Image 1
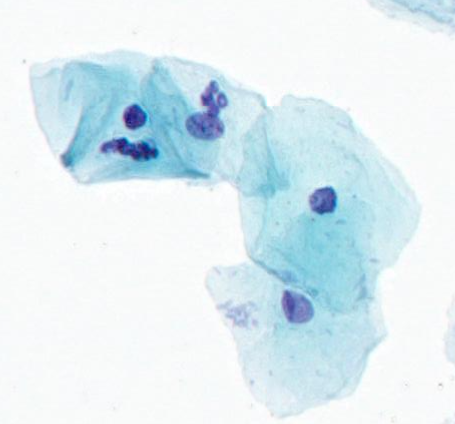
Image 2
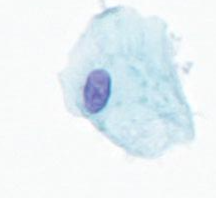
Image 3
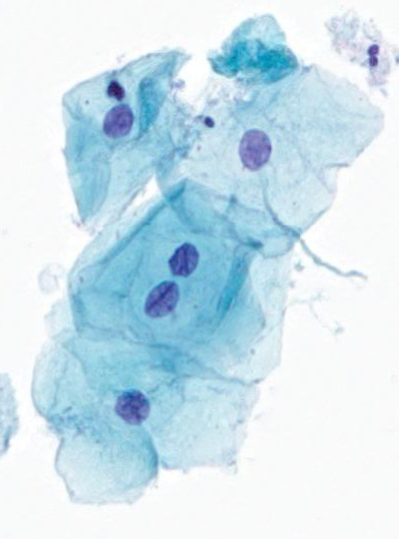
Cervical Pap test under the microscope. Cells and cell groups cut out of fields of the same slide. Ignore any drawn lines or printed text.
Image 1: intermediate squamous cell(s)
Image 2: intermediate squamous cell(s)
Image 3: intermediate squamous cell(s)